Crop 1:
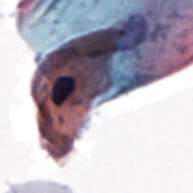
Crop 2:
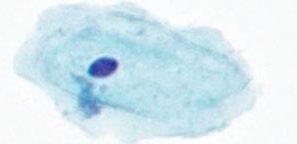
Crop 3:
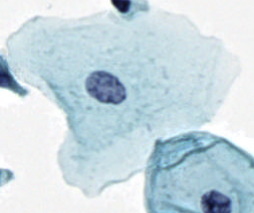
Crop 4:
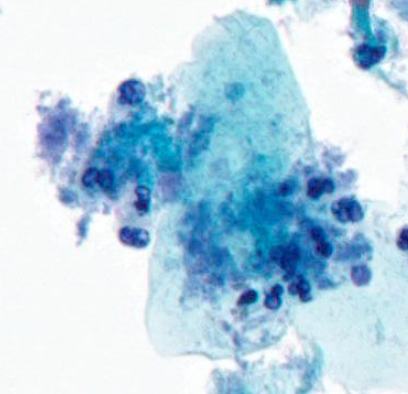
Cervical cytology, Papanicolaou stain.
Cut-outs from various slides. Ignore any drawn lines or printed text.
Crop 1: superficial squamous cell(s)
Crop 2: intermediate squamous cell(s)
Crop 3: intermediate squamous cell(s)
Crop 4: Gardnerella vaginalis (shift in flora suggestive of bacterial vaginosis)